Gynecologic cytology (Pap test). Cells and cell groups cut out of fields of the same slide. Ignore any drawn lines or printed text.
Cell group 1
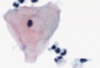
The finding here is superficial squamous cell(s).
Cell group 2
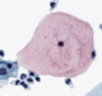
Read as superficial squamous cell(s).
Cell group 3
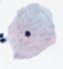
The finding here is superficial squamous cell(s).